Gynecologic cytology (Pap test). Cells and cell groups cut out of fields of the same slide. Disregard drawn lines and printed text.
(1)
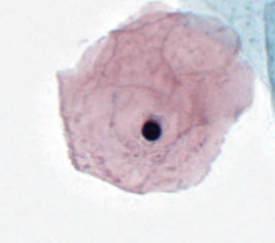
Superficial squamous cell(s).
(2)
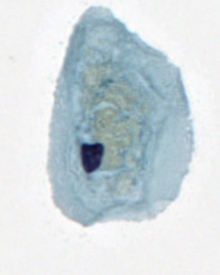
This shows superficial squamous cell(s).
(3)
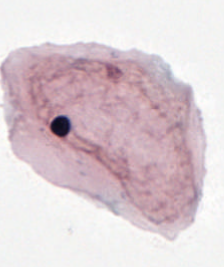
Seen here: superficial squamous cell(s) (category: normal cellular component).
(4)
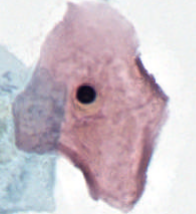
Superficial squamous cell(s). Category: normal cellular component.